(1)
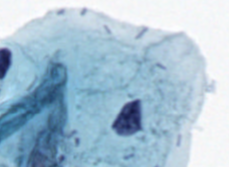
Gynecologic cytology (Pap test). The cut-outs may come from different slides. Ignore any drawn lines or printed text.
The finding here is intermediate squamous cell(s).
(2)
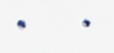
The finding here is neutrophil(s).
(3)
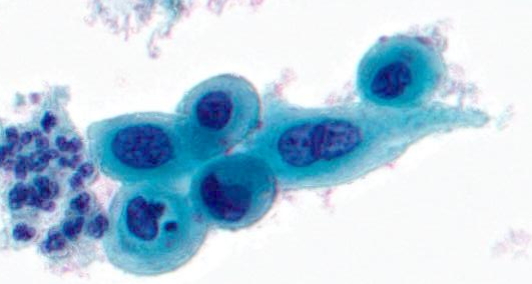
Read as ASC-H.